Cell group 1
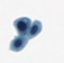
Pap test, light microscopy.
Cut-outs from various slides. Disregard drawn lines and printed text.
{"finding": "parabasal cell(s)", "category": "normal cellular component"}
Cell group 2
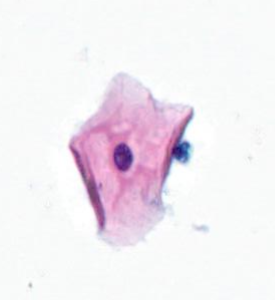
{"finding": "superficial squamous cell(s)", "category": "normal cellular component"}